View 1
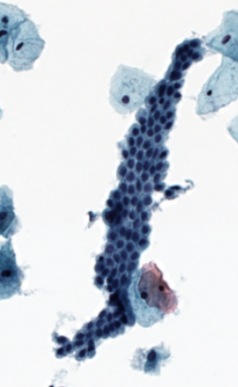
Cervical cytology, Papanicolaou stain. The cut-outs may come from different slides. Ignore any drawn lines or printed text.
Interpretation: endocervical glandular cell(s).
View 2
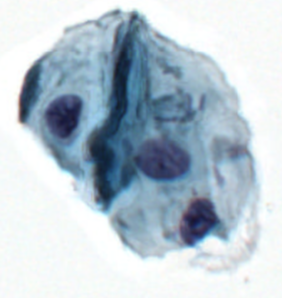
Seen here: intermediate squamous cell(s) (category: normal cellular component).
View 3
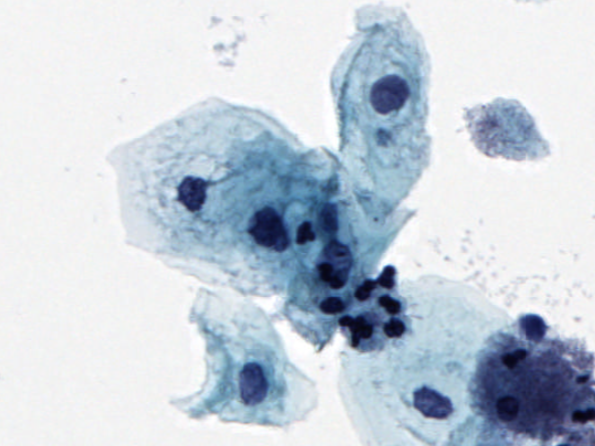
Interpretation: intermediate squamous cell(s).
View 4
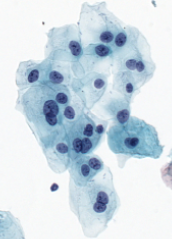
Interpretation: low-grade squamous intraepithelial lesion (LSIL).
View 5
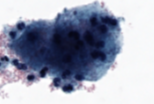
Interpretation: Gardnerella vaginalis.